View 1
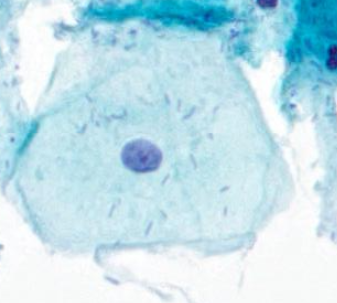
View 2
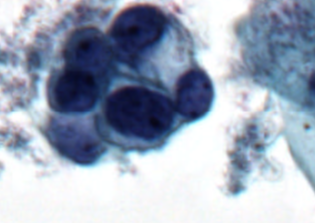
Cervical cytology, Papanicolaou stain.
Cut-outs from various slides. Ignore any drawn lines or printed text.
View 1: intermediate squamous cell(s)
View 2: atypical endocervical cells, NOS